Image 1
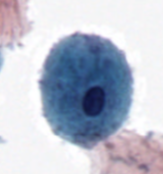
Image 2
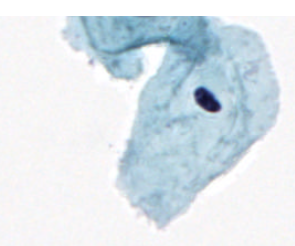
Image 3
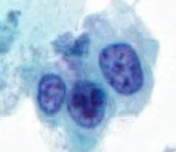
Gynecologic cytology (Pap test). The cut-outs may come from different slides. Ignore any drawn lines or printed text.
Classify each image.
Image 1: squamous metaplasia
Image 2: superficial squamous cell(s)
Image 3: atypical squamous cells, cannot exclude HSIL (ASC-H)